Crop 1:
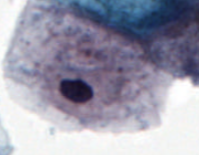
Cervical Pap test under the microscope.
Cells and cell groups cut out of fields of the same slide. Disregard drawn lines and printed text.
{"finding": "superficial squamous cell(s)", "category": "normal cellular component"}
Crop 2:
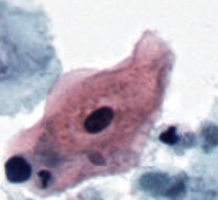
{"finding": "superficial squamous cell(s)", "category": "normal cellular component"}
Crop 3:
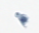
{"finding": "Trichomonas vaginalis", "category": "organism"}
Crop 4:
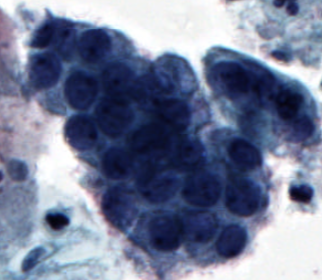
{"finding": "endocervical cell(s)", "category": "normal cellular component"}